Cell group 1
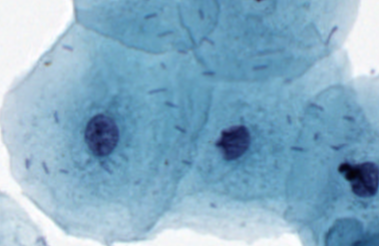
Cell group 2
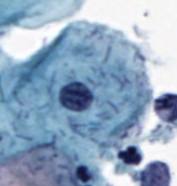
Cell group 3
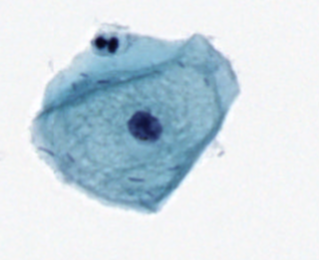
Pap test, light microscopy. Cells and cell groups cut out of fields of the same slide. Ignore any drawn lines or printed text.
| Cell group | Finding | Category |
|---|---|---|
| 1 | intermediate squamous cell(s) | normal cellular component |
| 2 | intermediate squamous cell(s) | normal cellular component |
| 3 | intermediate squamous cell(s) | normal cellular component |